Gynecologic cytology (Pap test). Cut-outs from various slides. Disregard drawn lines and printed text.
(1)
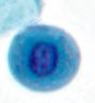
Finding: Gardnerella vaginalis
Category: organism
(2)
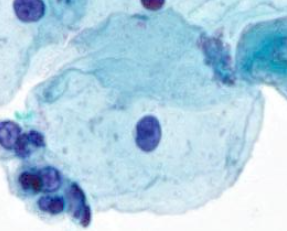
Finding: intermediate squamous cell(s)
Category: normal cellular component
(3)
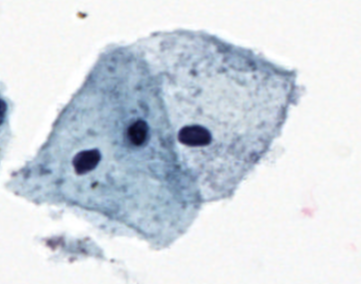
Finding: Gardnerella vaginalis
Category: organism
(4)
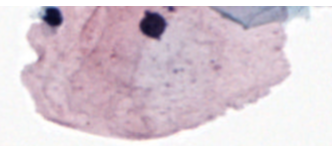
Finding: superficial squamous cell(s)
Category: normal cellular component
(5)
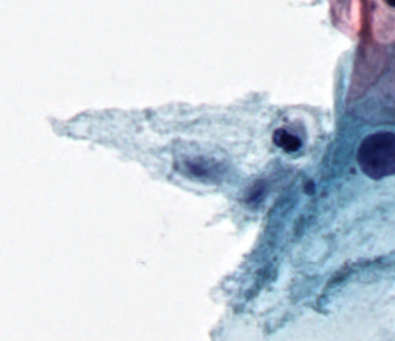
Finding: Trichomonas vaginalis
Category: organism
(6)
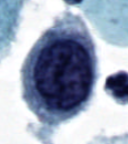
Finding: atypical squamous cells, cannot exclude HSIL (ASC-H)
Category: epithelial cell abnormality, squamous
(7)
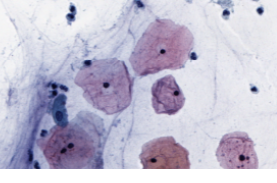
Finding: superficial squamous cell(s)
Category: normal cellular component
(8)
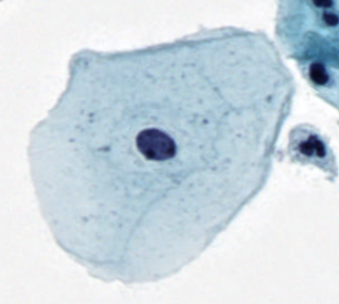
Finding: intermediate squamous cell(s)
Category: normal cellular component